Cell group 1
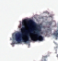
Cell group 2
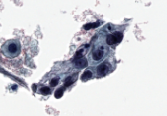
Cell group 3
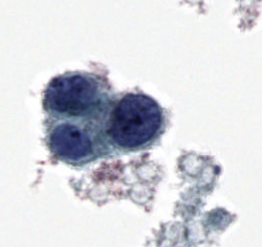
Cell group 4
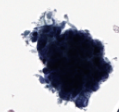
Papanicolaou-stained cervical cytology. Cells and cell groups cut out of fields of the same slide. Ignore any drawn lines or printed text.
Cell group 1: HSIL
Cell group 2: HSIL
Cell group 3: HSIL
Cell group 4: HSIL